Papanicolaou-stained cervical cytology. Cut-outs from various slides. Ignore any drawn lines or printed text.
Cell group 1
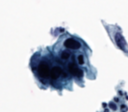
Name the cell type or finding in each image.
Interpretation: LSIL.
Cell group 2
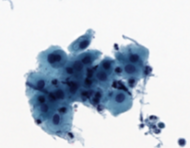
The finding here is squamous metaplasia.
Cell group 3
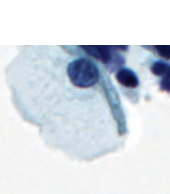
Intermediate squamous cell(s).
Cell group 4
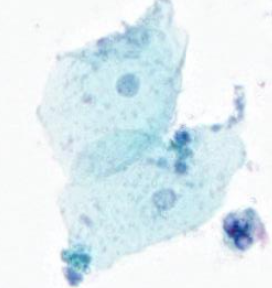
Seen here: superficial squamous cell(s) (category: normal cellular component).
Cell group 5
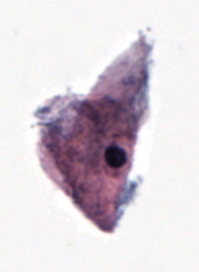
Superficial squamous cell(s).